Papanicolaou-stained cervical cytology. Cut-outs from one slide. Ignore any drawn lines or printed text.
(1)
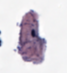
Interpretation: superficial squamous cell(s).
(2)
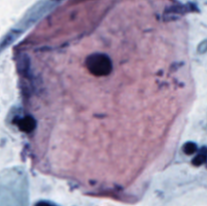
Interpretation: superficial squamous cell(s).